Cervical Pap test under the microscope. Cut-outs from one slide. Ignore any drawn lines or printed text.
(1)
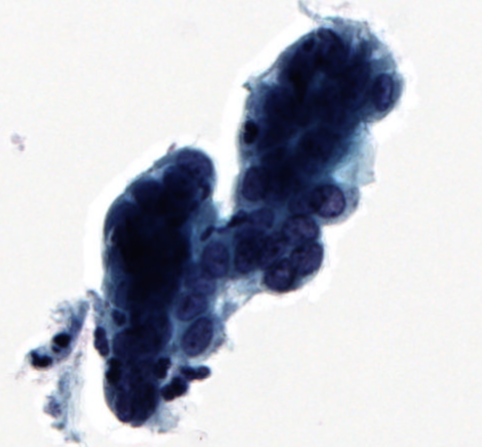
{"finding": "endocervical cells with repair", "category": "non-neoplastic finding"}
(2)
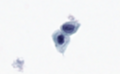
{"finding": "HSIL", "category": "epithelial cell abnormality, squamous"}